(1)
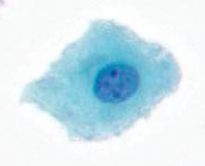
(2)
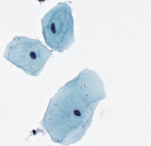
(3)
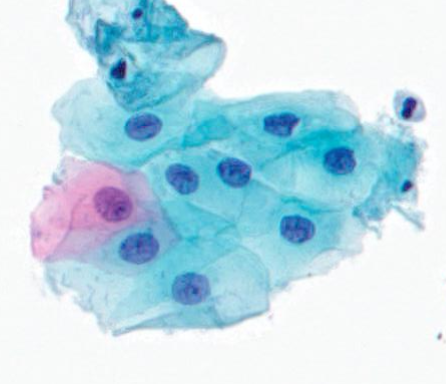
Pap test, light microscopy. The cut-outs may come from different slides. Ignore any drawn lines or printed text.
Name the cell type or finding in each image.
Image 1: squamous metaplasia
Image 2: intermediate squamous cell(s)
Image 3: ASC-US